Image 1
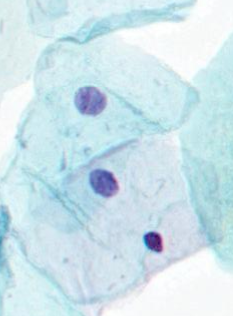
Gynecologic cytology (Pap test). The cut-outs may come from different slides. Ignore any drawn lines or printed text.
This shows intermediate squamous cell(s).
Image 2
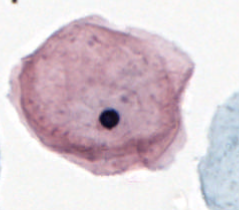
Interpretation: superficial squamous cell(s).
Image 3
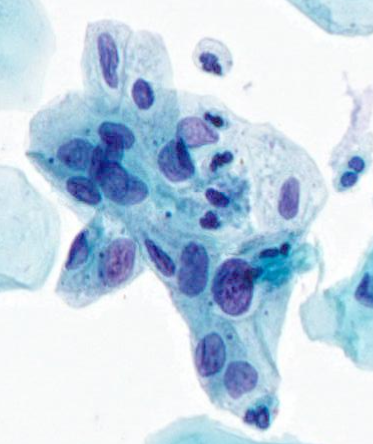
High-grade squamous intraepithelial lesion (HSIL). Category: epithelial cell abnormality, squamous.
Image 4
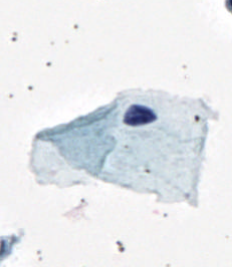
Read as intermediate squamous cell(s).
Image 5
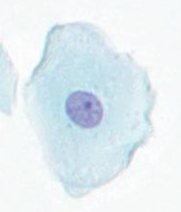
Intermediate squamous cell(s).
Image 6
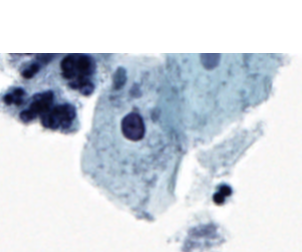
Intermediate squamous cell(s).
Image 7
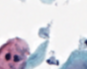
Seen here: Trichomonas vaginalis (category: organism).
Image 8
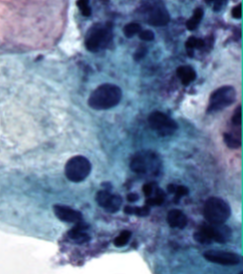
This shows intermediate squamous cell(s).